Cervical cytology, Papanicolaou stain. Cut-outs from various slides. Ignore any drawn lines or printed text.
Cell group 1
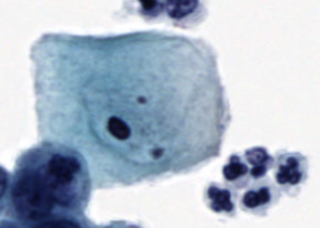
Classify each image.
This shows superficial squamous cell(s).
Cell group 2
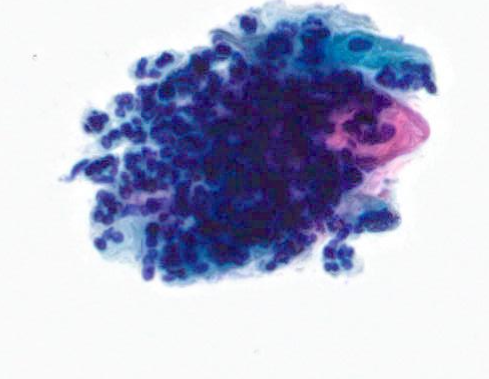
Neutrophil(s).
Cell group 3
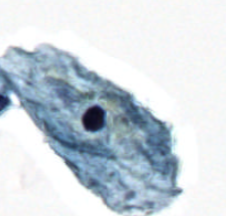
The finding here is intermediate squamous cell(s).
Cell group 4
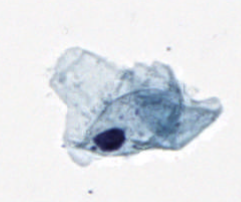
This shows superficial squamous cell(s).
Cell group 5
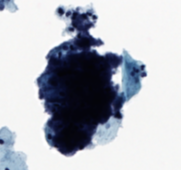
Read as Gardnerella vaginalis.
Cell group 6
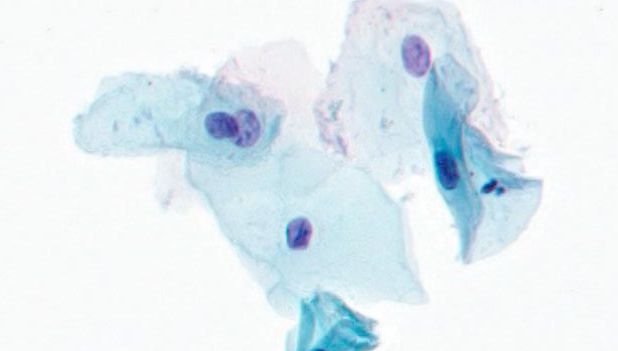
Intermediate squamous cell(s).